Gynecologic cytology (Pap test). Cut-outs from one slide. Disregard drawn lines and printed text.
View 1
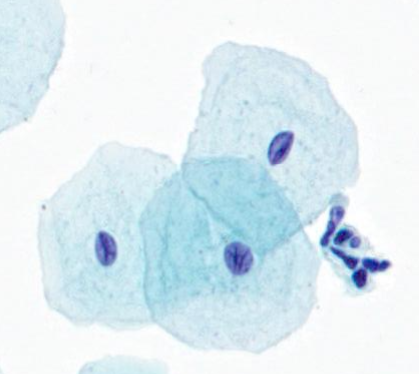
Finding: intermediate squamous cell(s)
Category: normal cellular component
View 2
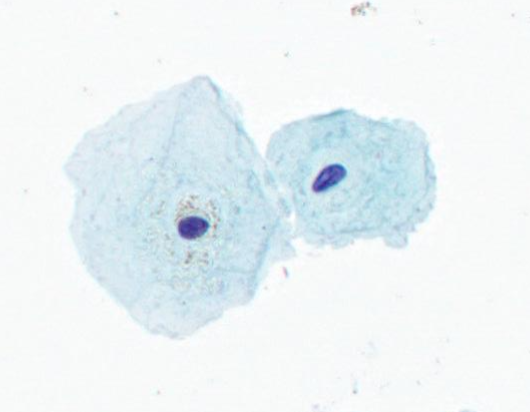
Finding: intermediate squamous cell(s)
Category: normal cellular component
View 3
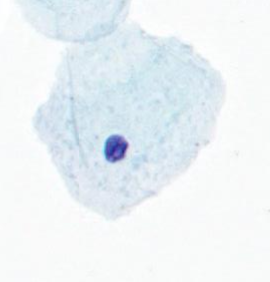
Finding: intermediate squamous cell(s)
Category: normal cellular component
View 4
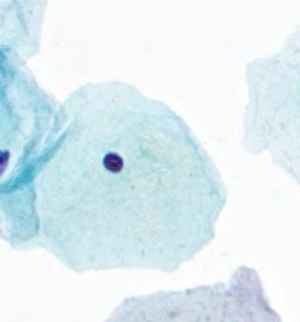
Finding: superficial squamous cell(s)
Category: normal cellular component
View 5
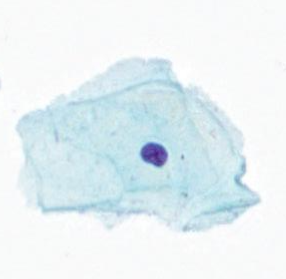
Finding: intermediate squamous cell(s)
Category: normal cellular component
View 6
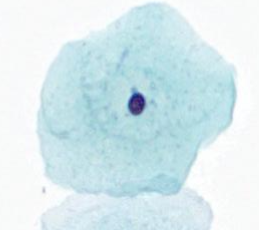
Finding: superficial squamous cell(s)
Category: normal cellular component